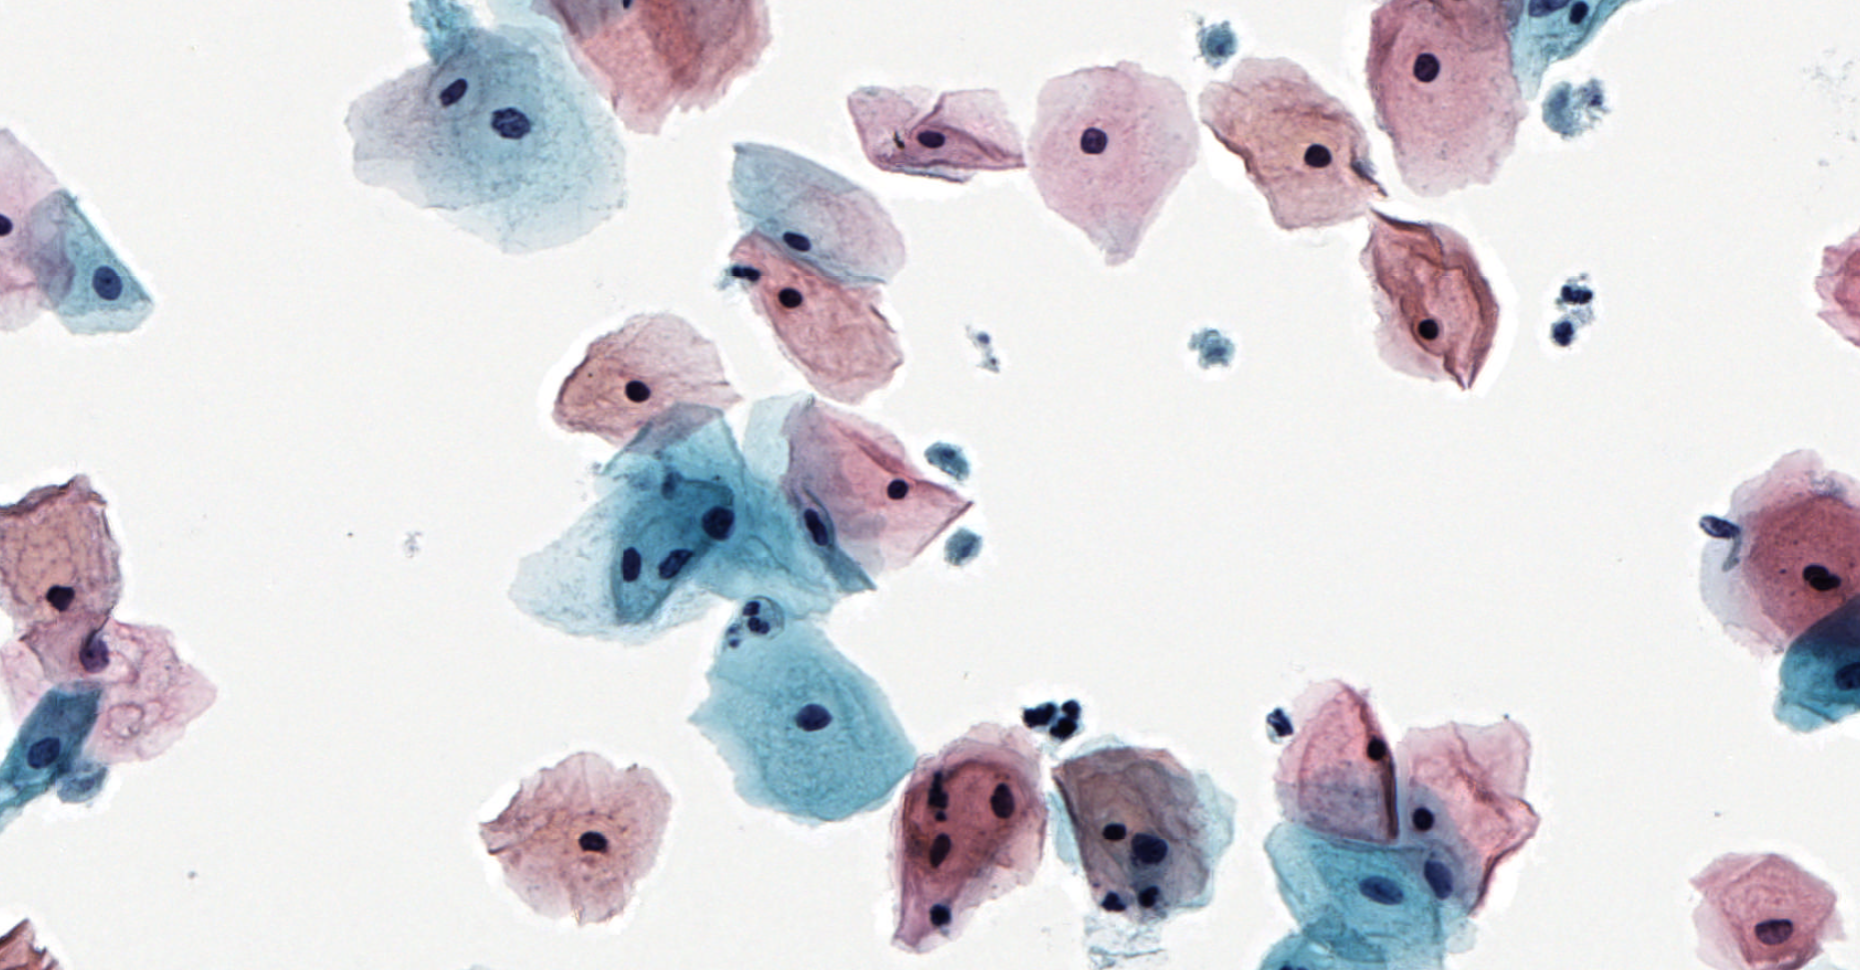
Pap test, light microscopy.
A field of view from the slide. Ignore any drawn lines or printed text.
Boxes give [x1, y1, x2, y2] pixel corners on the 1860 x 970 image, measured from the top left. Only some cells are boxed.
1. Superficial squamous cell(s): [0, 468, 235, 712]
2. Intermediate squamous cell(s): [360, 15, 672, 251]
3. Superficial squamous cell(s): [416, 715, 701, 934]
4. Superficial squamous cell(s): [536, 296, 733, 470]
5. Intermediate squamous cell(s): [733, 647, 968, 846]
6. Superficial squamous cell(s): [751, 393, 1020, 611]
7. Superficial squamous cell(s): [839, 49, 1047, 242]
8. Superficial squamous cell(s): [1224, 654, 1439, 869]
9. Superficial squamous cell(s): [1305, 206, 1518, 398]